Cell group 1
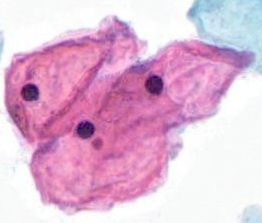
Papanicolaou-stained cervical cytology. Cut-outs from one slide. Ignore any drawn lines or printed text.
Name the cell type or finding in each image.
Seen here: superficial squamous cell(s) (category: normal cellular component).
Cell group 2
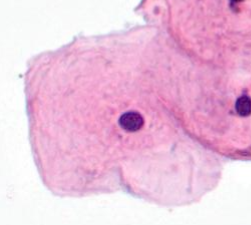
Superficial squamous cell(s).
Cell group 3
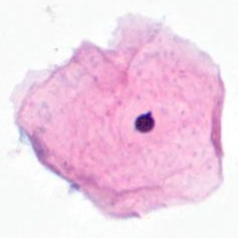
Superficial squamous cell(s). Category: normal cellular component.
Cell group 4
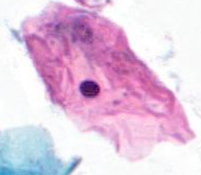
Superficial squamous cell(s). Category: normal cellular component.
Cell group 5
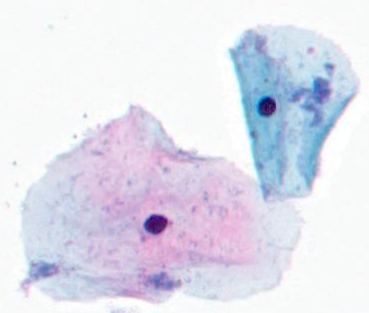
Read as superficial squamous cell(s).